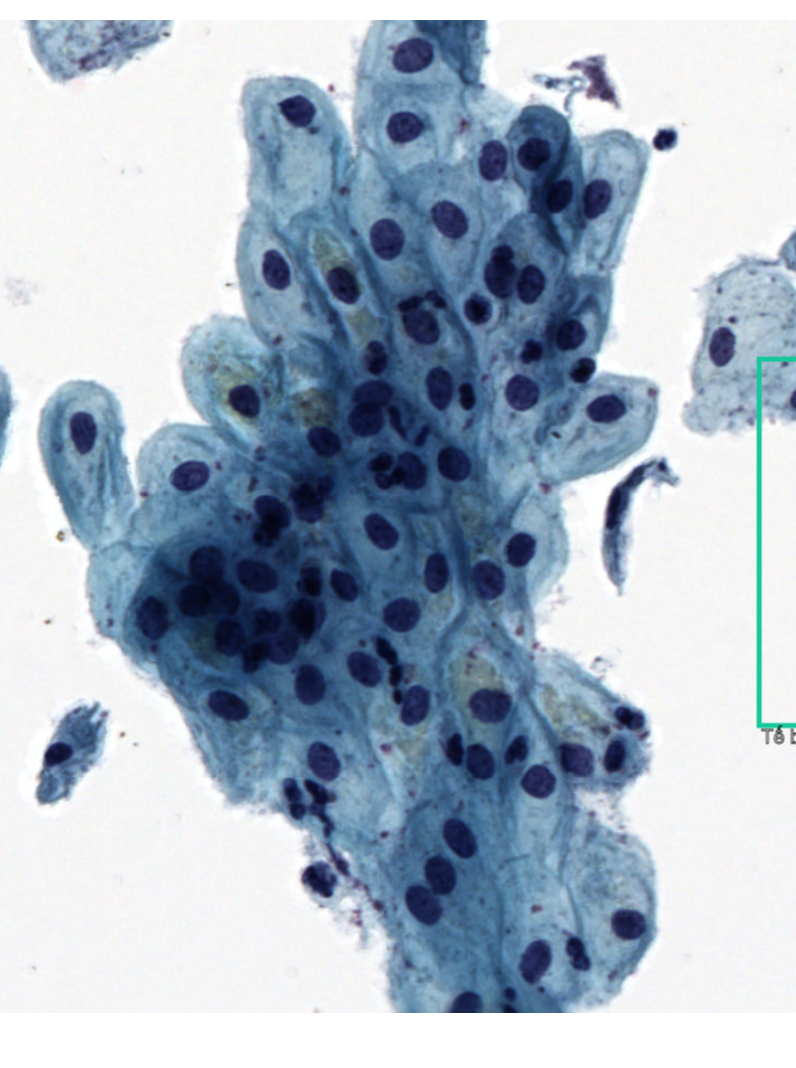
Papanicolaou-stained cervical cytology.
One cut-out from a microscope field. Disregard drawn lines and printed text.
This shows squamous cell(s) with a perinuclear halo.